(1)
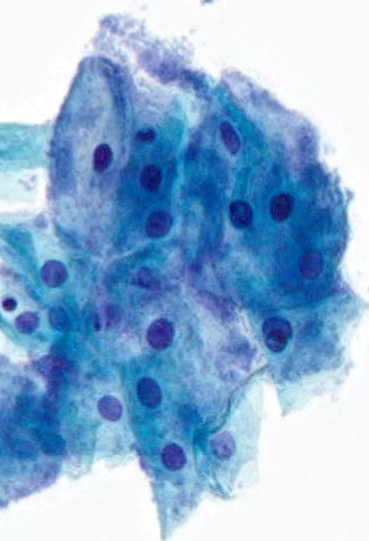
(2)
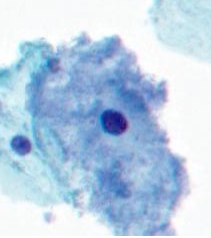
Cervical cytology, Papanicolaou stain.
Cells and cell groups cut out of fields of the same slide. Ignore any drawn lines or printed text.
Image 1: shift in flora suggestive of bacterial vaginosis
Image 2: shift in flora suggestive of bacterial vaginosis